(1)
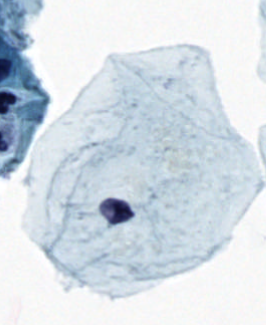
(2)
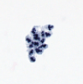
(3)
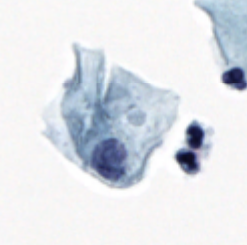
Cervical cytology, Papanicolaou stain.
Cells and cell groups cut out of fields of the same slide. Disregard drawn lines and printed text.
Image 1: intermediate squamous cell(s)
Image 2: neutrophil(s)
Image 3: intermediate squamous cell(s)